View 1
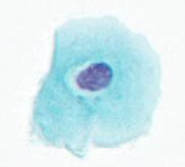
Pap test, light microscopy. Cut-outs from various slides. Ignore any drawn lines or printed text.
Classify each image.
Intermediate squamous cell(s).
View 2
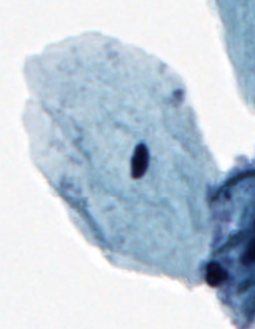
Interpretation: superficial squamous cell(s).
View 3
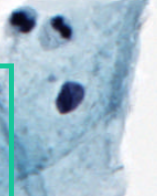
Intermediate squamous cell(s).
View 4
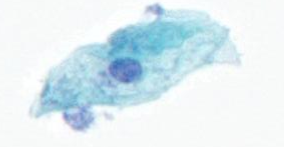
Seen here: intermediate squamous cell(s) (category: normal cellular component).
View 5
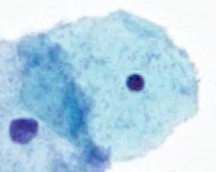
The finding here is intermediate squamous cell(s).
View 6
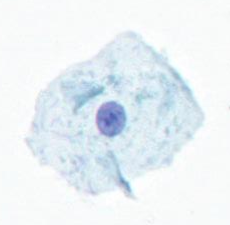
This shows intermediate squamous cell(s).